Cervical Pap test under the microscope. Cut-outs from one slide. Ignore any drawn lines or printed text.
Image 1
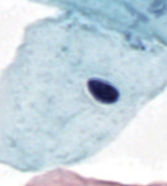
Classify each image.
This shows superficial squamous cell(s).
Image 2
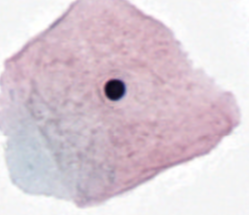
Seen here: superficial squamous cell(s) (category: normal cellular component).
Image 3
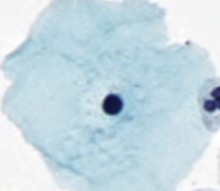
Interpretation: superficial squamous cell(s).
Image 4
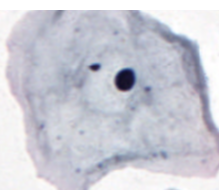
Read as superficial squamous cell(s).
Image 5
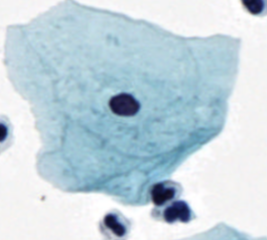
Superficial squamous cell(s). Category: normal cellular component.